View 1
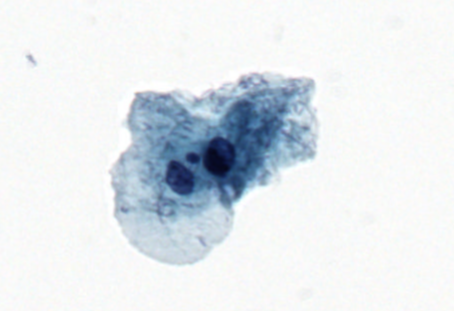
Gynecologic cytology (Pap test).
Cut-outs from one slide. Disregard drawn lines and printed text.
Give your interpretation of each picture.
This shows shift in flora suggestive of bacterial vaginosis.
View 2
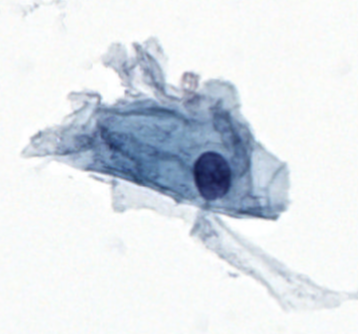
Seen here: intermediate squamous cell(s) (category: normal cellular component).
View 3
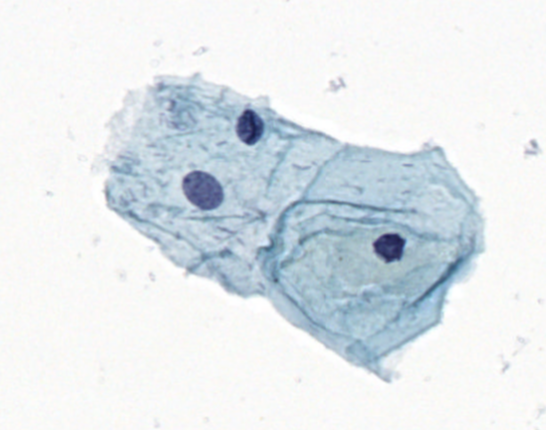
The finding here is intermediate squamous cell(s).
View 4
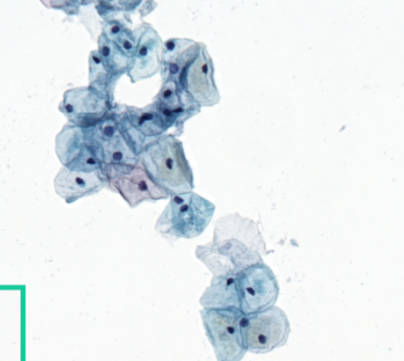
Seen here: intermediate squamous cell(s) (category: normal cellular component).